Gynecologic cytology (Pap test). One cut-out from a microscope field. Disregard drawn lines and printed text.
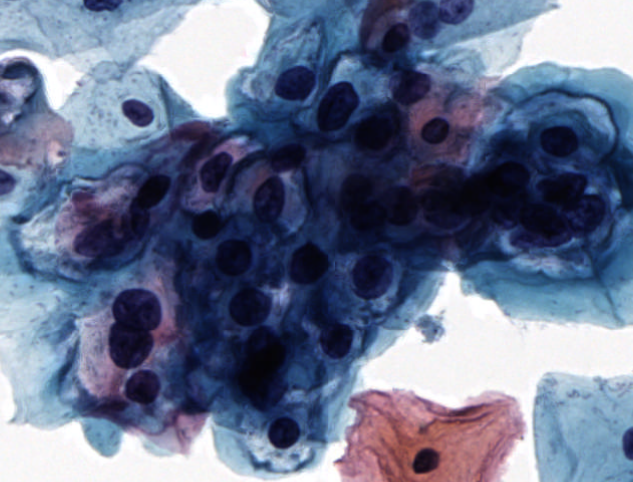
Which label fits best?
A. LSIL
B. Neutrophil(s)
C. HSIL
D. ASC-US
A. LSIL